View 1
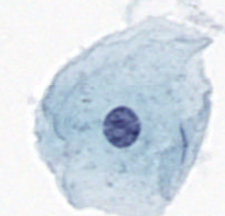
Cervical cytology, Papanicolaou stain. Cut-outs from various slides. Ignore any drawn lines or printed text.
Interpretation: intermediate squamous cell(s).
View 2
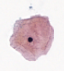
Read as superficial squamous cell(s).
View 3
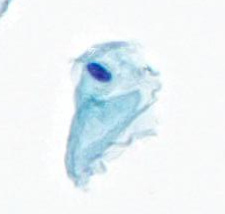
Interpretation: superficial squamous cell(s).
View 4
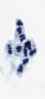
The finding here is polymorphonuclear neutrophil(s).
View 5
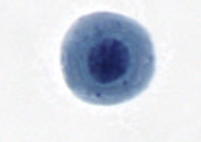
Parabasal cell(s).
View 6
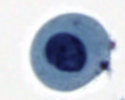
Seen here: parabasal cell(s) (category: normal cellular component).